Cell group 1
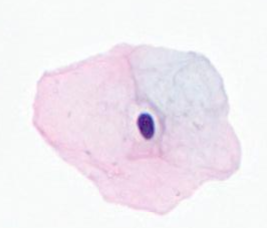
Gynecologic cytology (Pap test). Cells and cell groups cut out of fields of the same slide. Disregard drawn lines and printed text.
The finding here is superficial squamous cell(s).
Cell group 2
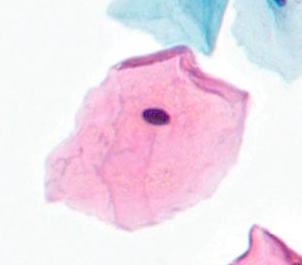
Superficial squamous cell(s). Category: normal cellular component.
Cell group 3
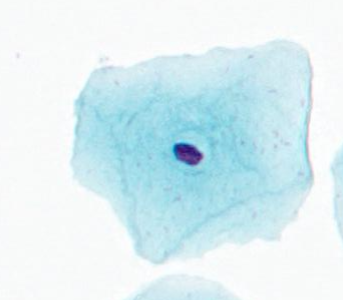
The finding here is superficial squamous cell(s).
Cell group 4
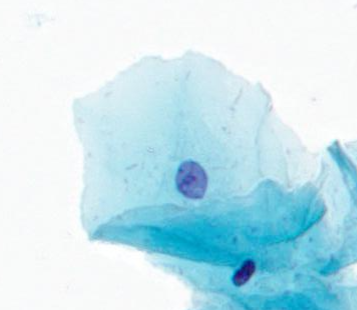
The finding here is intermediate squamous cell(s).
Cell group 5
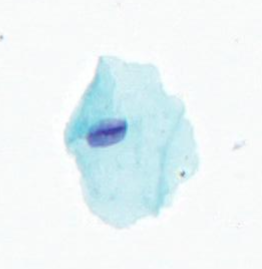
Interpretation: intermediate squamous cell(s).
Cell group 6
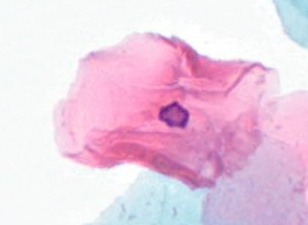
This shows superficial squamous cell(s).
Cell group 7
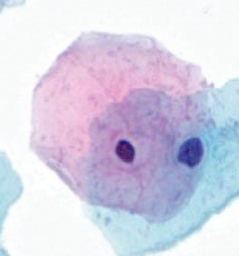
This shows superficial squamous cell(s).
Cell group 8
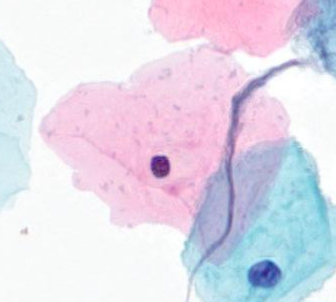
Read as superficial squamous cell(s).